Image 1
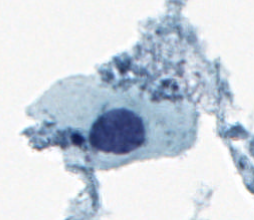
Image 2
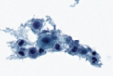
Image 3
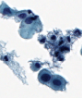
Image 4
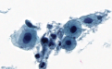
Pap test, light microscopy.
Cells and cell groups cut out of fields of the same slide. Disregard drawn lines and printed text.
Image 1: LSIL
Image 2: parabasal cell(s)
Image 3: parabasal cell(s)
Image 4: parabasal cell(s)